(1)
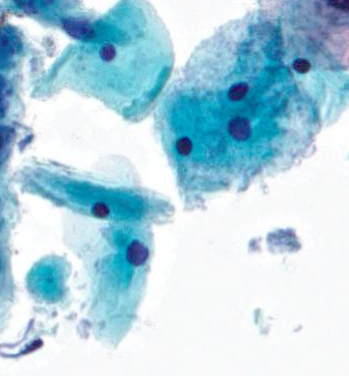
Gynecologic cytology (Pap test).
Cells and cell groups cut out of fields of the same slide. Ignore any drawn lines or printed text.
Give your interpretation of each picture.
Shift in flora suggestive of bacterial vaginosis. Category: organism.
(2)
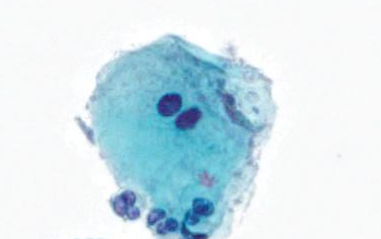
Read as intermediate squamous cell(s).
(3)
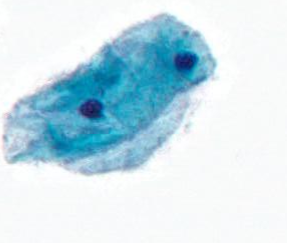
Shift in flora suggestive of bacterial vaginosis.
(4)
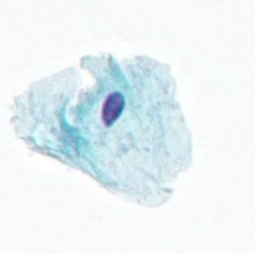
Intermediate squamous cell(s).